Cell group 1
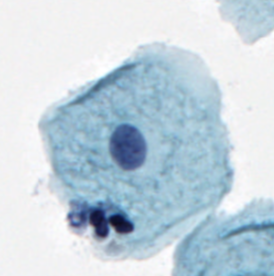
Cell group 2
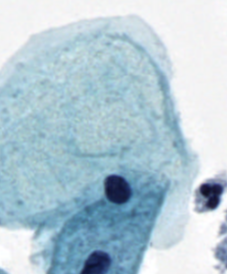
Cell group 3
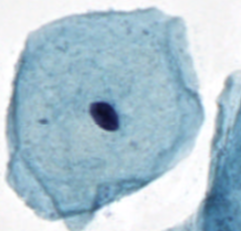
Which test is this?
Cervical cytology, Papanicolaou stain.
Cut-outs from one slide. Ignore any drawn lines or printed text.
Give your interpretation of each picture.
Cell group 1: intermediate squamous cell(s)
Cell group 2: superficial squamous cell(s)
Cell group 3: intermediate squamous cell(s)